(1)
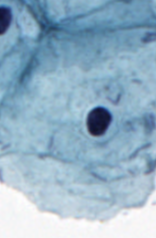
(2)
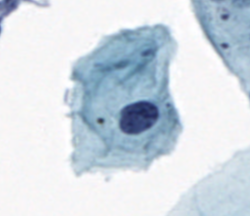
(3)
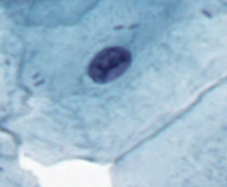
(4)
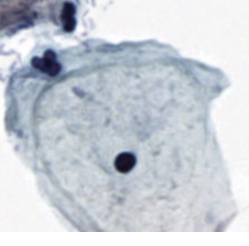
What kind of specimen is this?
Cervical Pap test under the microscope.
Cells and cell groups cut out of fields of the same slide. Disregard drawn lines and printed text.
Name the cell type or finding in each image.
Image 1: superficial squamous cell(s)
Image 2: intermediate squamous cell(s)
Image 3: intermediate squamous cell(s)
Image 4: superficial squamous cell(s)